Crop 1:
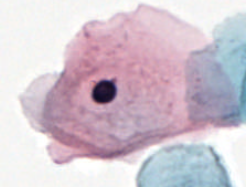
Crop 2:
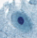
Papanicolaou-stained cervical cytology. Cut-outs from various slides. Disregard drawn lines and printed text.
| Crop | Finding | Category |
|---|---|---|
| 1 | superficial squamous cell(s) | normal cellular component |
| 2 | parabasal cell(s) | normal cellular component |